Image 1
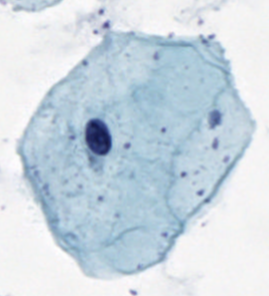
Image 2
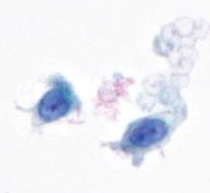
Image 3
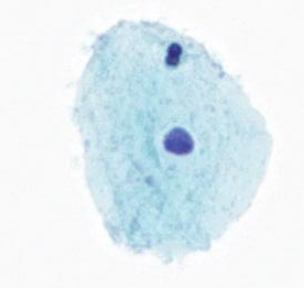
Cervical cytology, Papanicolaou stain.
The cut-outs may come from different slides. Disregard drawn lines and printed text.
Image 1: intermediate squamous cell(s)
Image 2: HSIL
Image 3: intermediate squamous cell(s)